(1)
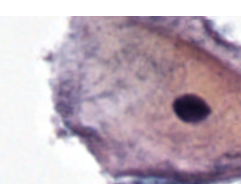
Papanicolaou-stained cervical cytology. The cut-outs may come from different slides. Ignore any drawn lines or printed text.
The finding here is superficial squamous cell(s).
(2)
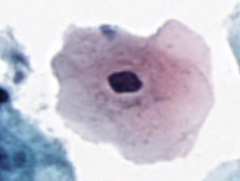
Interpretation: ASC-US.
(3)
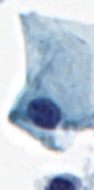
The finding here is intermediate squamous cell(s).
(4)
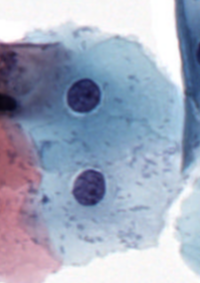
Interpretation: intermediate squamous cell(s).